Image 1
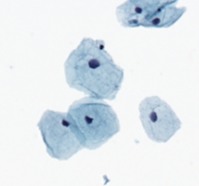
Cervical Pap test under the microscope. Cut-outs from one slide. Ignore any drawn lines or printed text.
Finding: superficial squamous cell(s)
Category: normal cellular component
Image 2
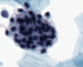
Finding: neutrophil(s)
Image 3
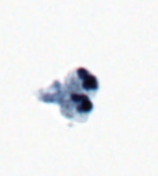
Finding: neutrophil(s)